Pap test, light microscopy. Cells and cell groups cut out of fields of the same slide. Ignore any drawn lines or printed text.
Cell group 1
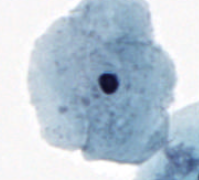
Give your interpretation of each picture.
The finding here is superficial squamous cell(s).
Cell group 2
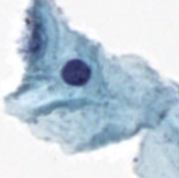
Interpretation: intermediate squamous cell(s).
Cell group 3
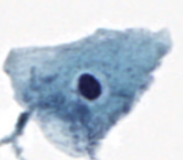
Seen here: superficial squamous cell(s) (category: normal cellular component).
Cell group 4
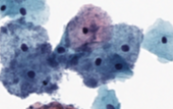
Seen here: Gardnerella vaginalis (shift in flora suggestive of bacterial vaginosis) (category: organism).
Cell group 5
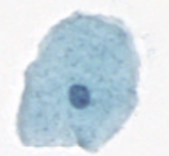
Intermediate squamous cell(s).